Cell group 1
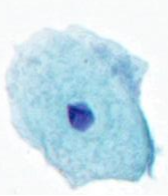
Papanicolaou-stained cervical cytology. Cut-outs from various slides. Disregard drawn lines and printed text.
This shows intermediate squamous cell(s).
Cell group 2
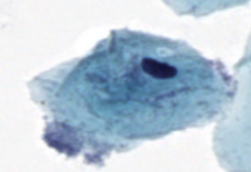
This shows superficial squamous cell(s).
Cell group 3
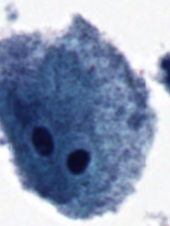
Read as shift in flora suggestive of bacterial vaginosis.
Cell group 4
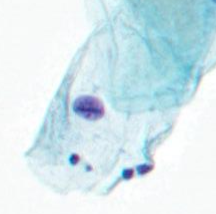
Interpretation: intermediate squamous cell(s).
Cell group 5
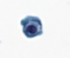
Low-grade squamous intraepithelial lesion (LSIL). Category: epithelial cell abnormality, squamous.